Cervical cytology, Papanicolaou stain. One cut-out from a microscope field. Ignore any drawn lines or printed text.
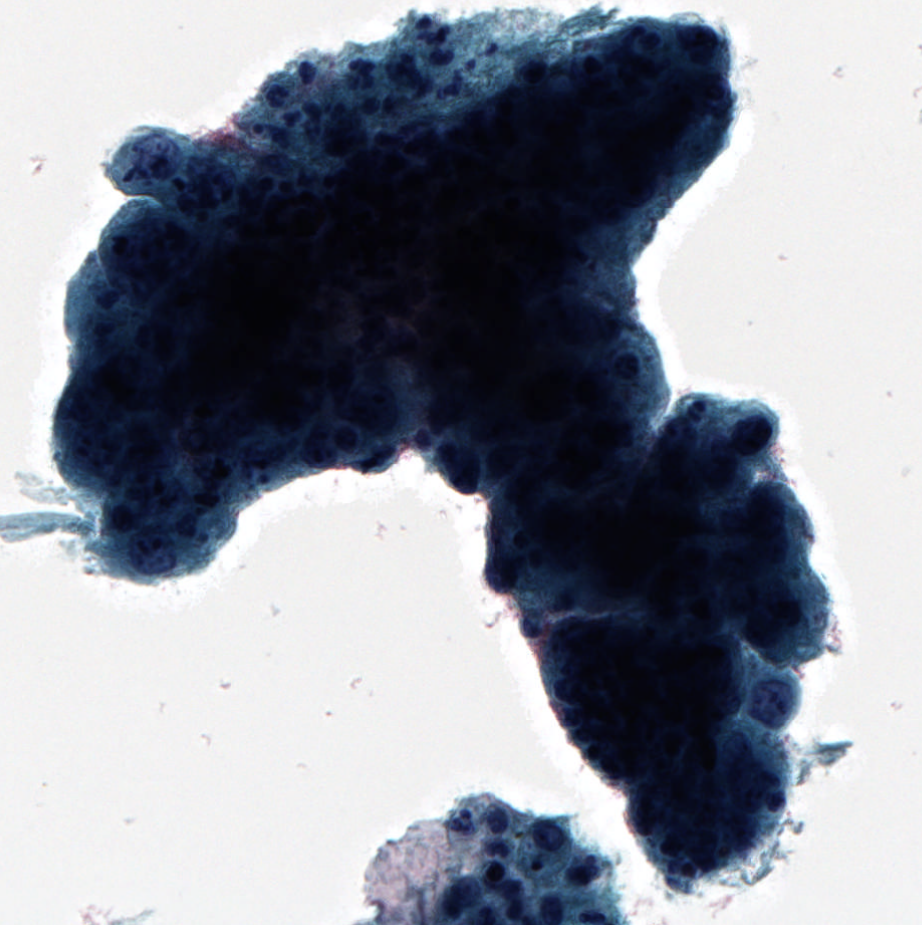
HSIL. Category: epithelial cell abnormality, squamous.